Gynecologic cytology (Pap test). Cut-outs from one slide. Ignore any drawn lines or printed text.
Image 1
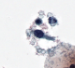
Finding: atypical glandular cells, NOS
Category: epithelial cell abnormality, glandular
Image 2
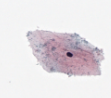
Finding: superficial squamous cell(s)
Category: normal cellular component